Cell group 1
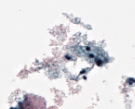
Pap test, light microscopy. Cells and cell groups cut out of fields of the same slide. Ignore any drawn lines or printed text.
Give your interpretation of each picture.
Seen here: fungal organisms morphologically consistent with Candida spp. (category: organism).
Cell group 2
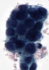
Interpretation: adenocarcinoma, not otherwise specified.
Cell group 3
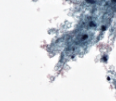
The finding here is fungal organisms morphologically consistent with Candida spp.
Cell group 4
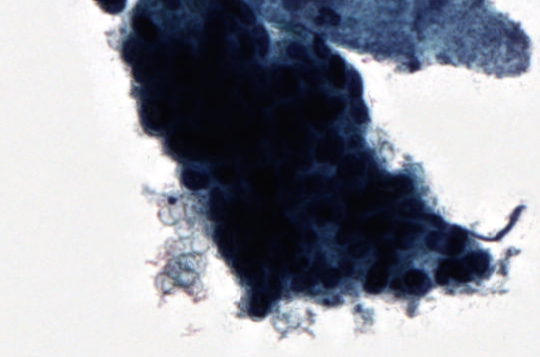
Interpretation: atypical glandular cells, not otherwise specified (AGC-NOS).
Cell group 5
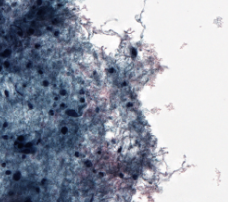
Read as fungal organisms morphologically consistent with Candida spp.